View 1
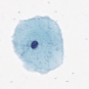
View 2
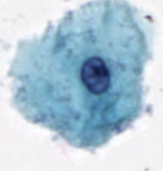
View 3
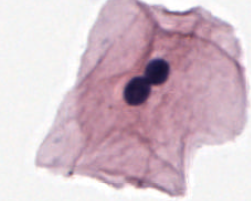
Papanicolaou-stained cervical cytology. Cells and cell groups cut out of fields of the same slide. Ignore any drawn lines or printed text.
View 1: intermediate squamous cell(s)
View 2: intermediate squamous cell(s)
View 3: superficial squamous cell(s)